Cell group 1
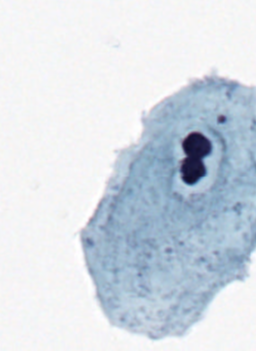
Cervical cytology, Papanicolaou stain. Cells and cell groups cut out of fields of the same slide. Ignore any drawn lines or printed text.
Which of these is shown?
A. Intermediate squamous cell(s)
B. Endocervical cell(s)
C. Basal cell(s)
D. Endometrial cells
A. Intermediate squamous cell(s)
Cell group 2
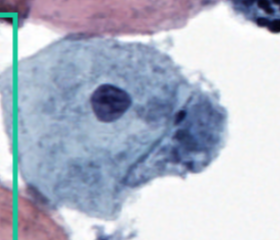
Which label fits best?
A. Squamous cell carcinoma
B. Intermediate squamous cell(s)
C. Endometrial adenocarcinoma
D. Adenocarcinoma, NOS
B. Intermediate squamous cell(s)
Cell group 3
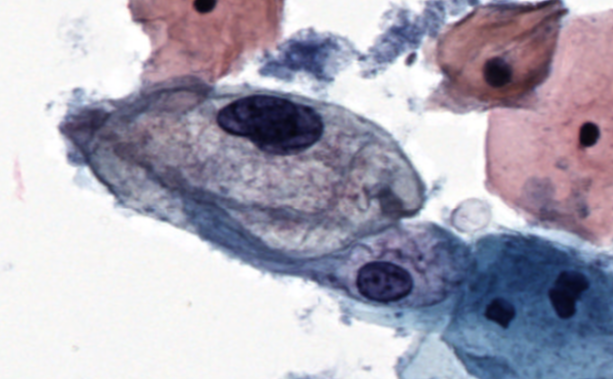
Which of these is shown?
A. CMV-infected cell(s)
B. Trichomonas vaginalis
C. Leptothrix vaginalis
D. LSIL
D. LSIL